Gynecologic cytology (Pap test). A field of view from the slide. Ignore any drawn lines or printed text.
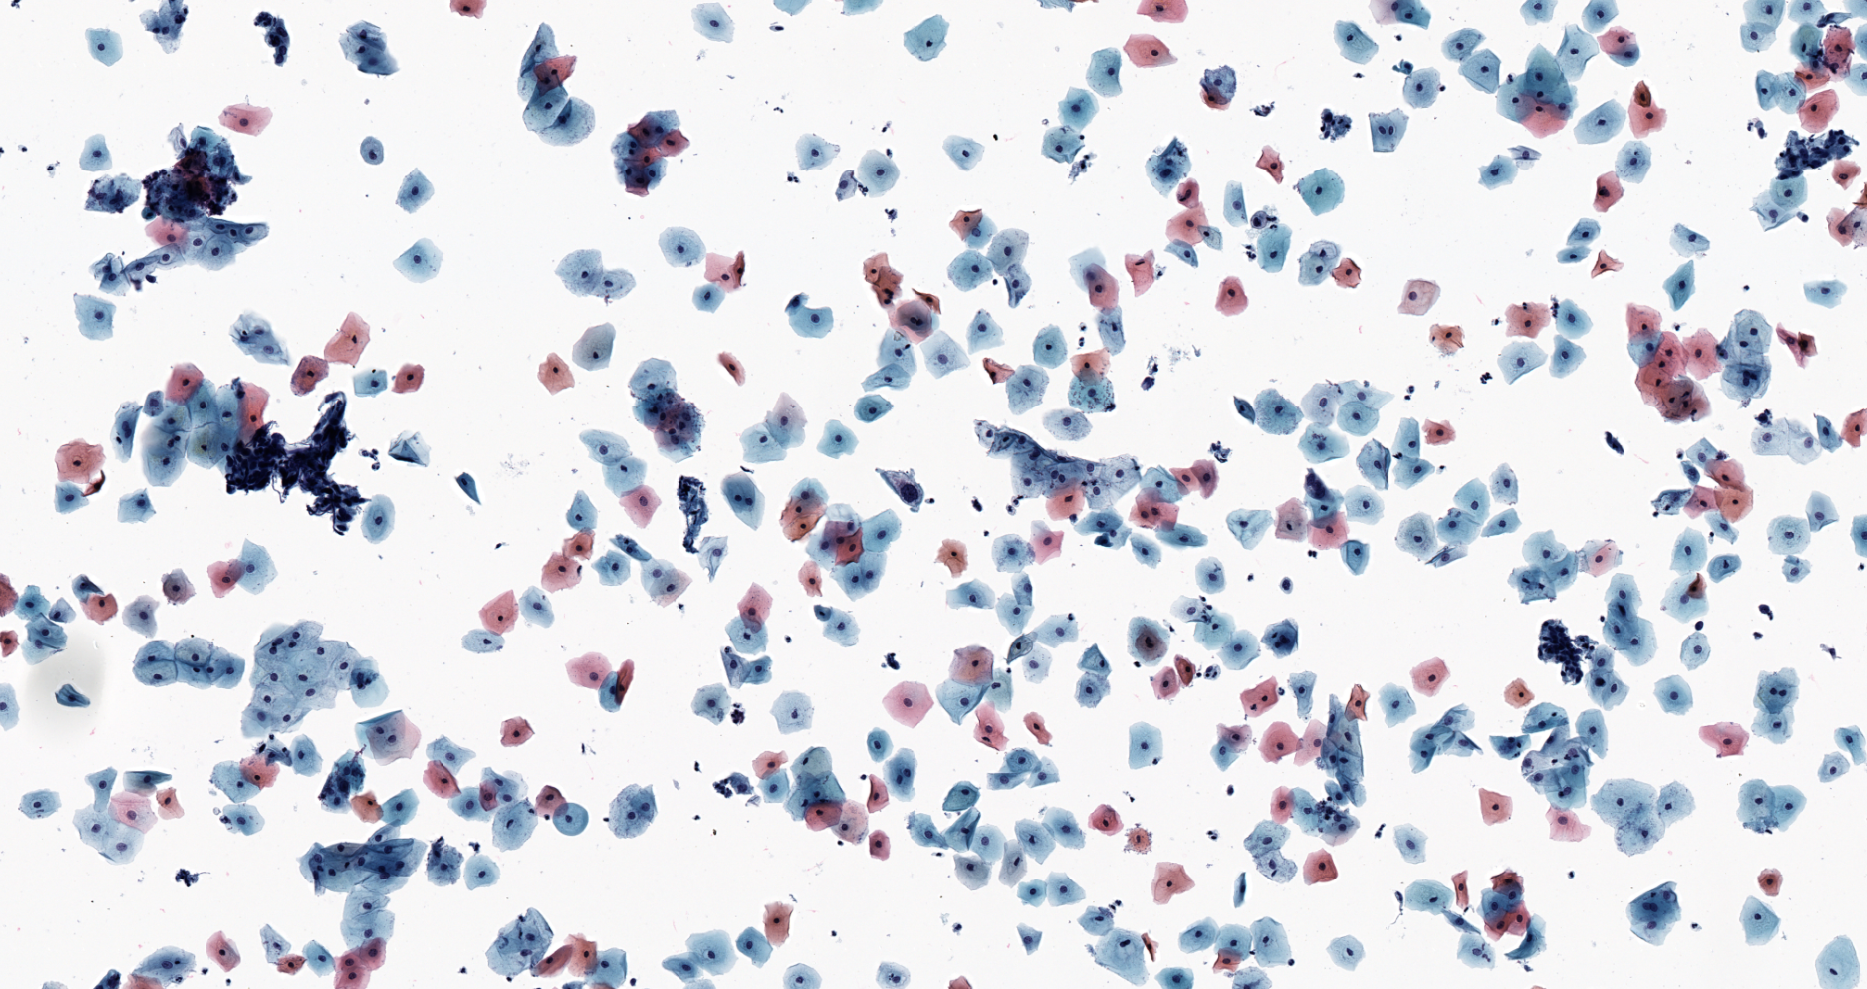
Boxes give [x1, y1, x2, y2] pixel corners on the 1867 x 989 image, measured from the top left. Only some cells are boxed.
1. Endocervical glandular cell(s): [223, 388, 372, 539]
2. Endocervical glandular cell(s): [1528, 606, 1599, 687]
3. Endocervical glandular cell(s): [1743, 109, 1776, 153]
4. Endocervical glandular cell(s): [1767, 126, 1859, 182]